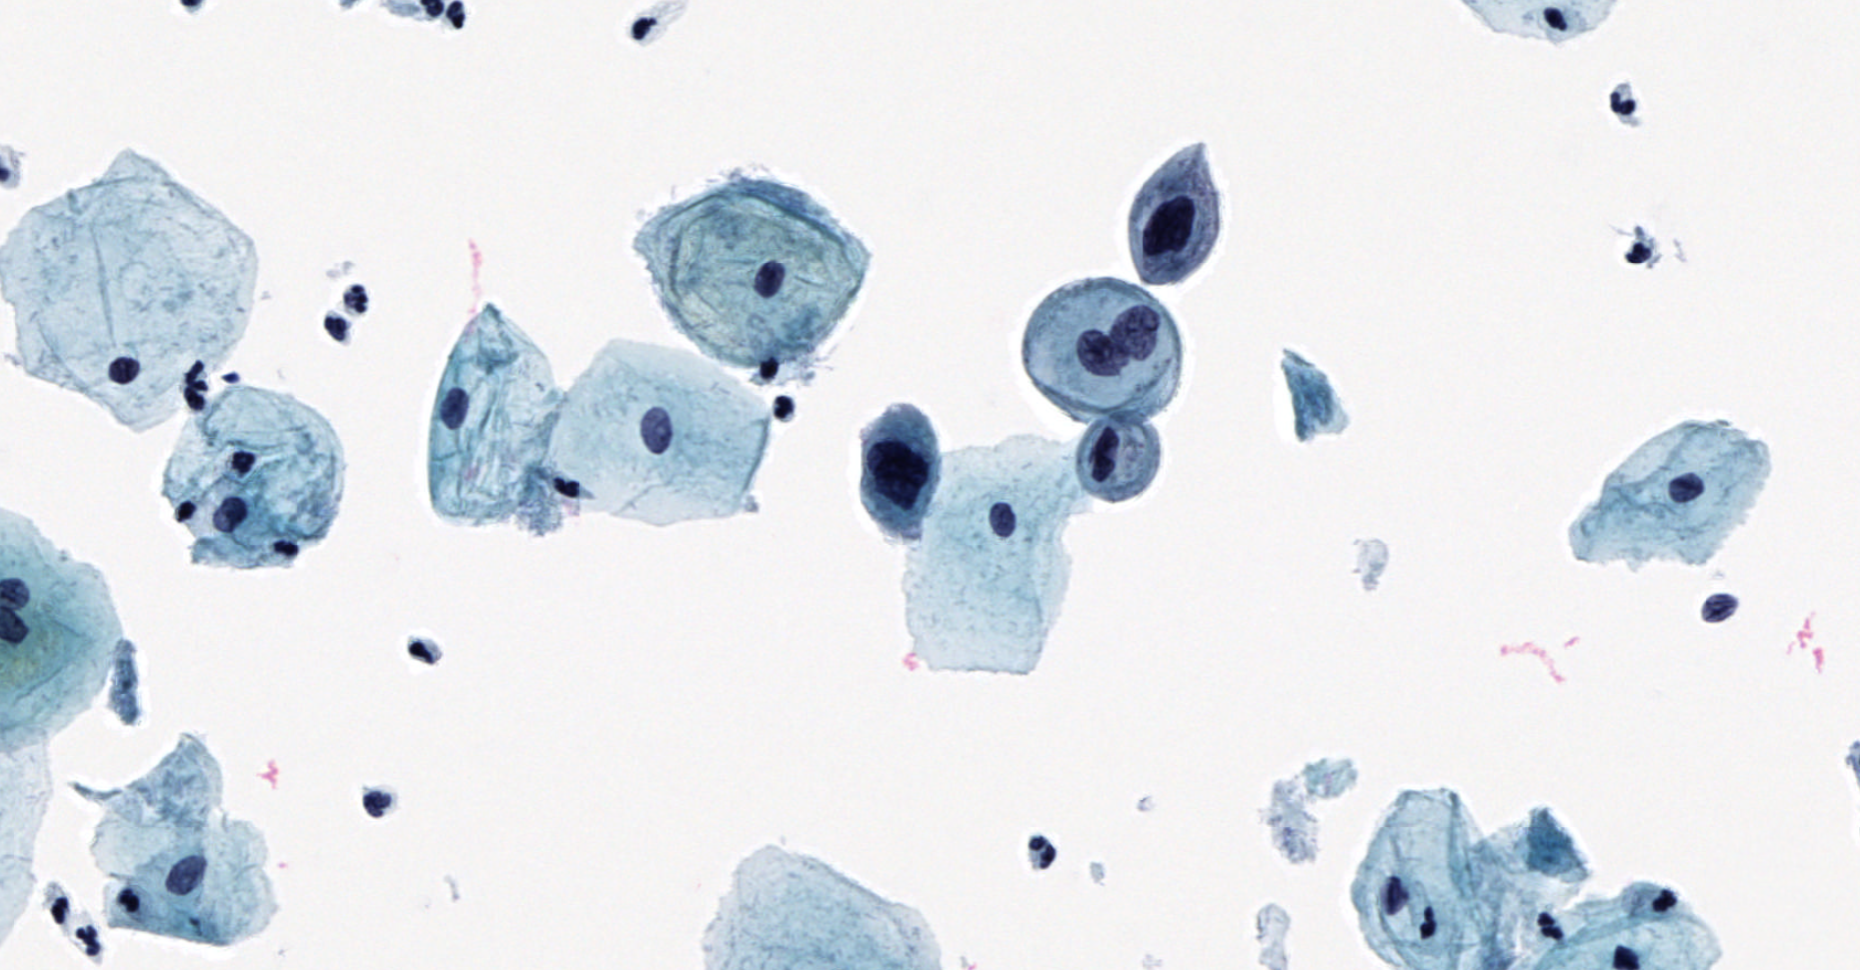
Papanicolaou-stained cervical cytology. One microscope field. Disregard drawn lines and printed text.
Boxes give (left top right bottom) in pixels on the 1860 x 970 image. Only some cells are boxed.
- (0 147 312 442): superficial squamous cell(s)
- (0 687 297 970): intermediate squamous cell(s)
- (345 268 623 534): intermediate squamous cell(s)
- (601 139 885 379): intermediate squamous cell(s)
- (798 375 970 576): atypical squamous cells, cannot exclude HSIL (ASC-H)
- (985 117 1313 502): high-grade squamous intraepithelial lesion (HSIL)
- (1514 383 1860 619): intermediate squamous cell(s)